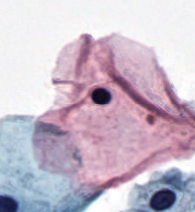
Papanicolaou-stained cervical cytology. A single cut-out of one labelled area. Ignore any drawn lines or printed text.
Finding: superficial squamous cell(s)
Category: normal cellular component